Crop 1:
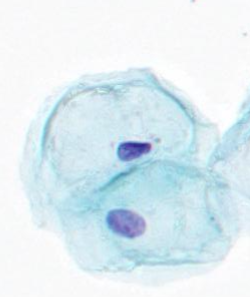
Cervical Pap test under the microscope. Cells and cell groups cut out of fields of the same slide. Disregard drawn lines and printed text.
Intermediate squamous cell(s).
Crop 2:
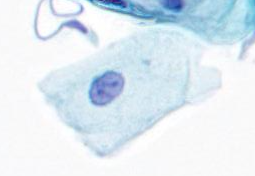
Intermediate squamous cell(s).
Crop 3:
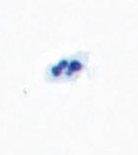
Neutrophil(s).
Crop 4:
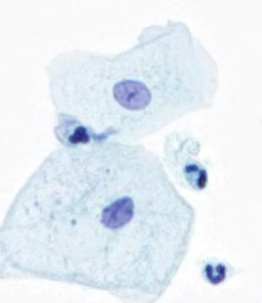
The finding here is intermediate squamous cell(s).
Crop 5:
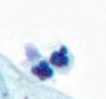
Interpretation: neutrophil(s).